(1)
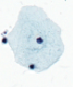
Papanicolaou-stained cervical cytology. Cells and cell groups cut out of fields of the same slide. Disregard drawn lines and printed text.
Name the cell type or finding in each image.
Seen here: superficial squamous cell(s) (category: normal cellular component).
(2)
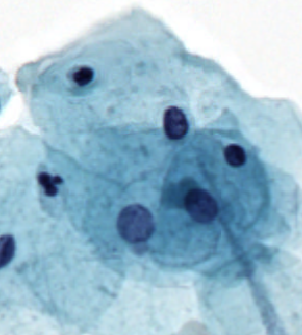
Intermediate squamous cell(s). Category: normal cellular component.
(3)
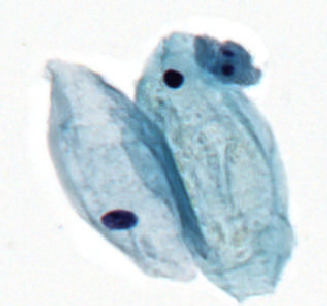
Intermediate squamous cell(s).
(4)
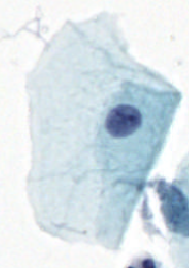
The finding here is intermediate squamous cell(s).